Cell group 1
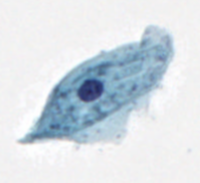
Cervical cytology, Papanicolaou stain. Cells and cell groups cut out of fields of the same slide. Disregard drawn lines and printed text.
Intermediate squamous cell(s). Category: normal cellular component.
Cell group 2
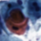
Seen here: keratotic change (category: non-neoplastic finding).
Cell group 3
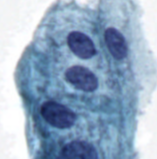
Read as intermediate squamous cell(s).
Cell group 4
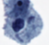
Interpretation: squamous cell(s) with repair.